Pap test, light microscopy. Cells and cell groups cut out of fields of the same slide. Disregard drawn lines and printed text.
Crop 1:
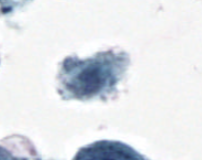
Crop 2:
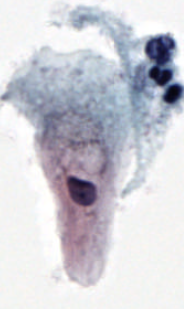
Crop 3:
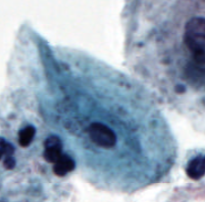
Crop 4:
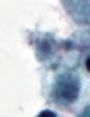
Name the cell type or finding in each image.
Crop 1: Trichomonas vaginalis
Crop 2: superficial squamous cell(s)
Crop 3: superficial squamous cell(s)
Crop 4: Trichomonas vaginalis